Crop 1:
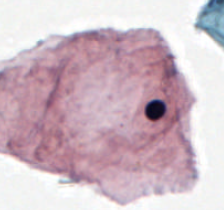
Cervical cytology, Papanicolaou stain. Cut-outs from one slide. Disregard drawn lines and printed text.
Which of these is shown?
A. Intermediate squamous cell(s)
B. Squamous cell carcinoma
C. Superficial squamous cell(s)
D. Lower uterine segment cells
C. Superficial squamous cell(s)
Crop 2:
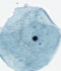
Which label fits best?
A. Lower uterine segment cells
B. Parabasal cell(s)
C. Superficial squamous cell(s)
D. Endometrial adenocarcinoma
C. Superficial squamous cell(s)
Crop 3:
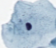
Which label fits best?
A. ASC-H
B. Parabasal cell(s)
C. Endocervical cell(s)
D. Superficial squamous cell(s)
D. Superficial squamous cell(s)